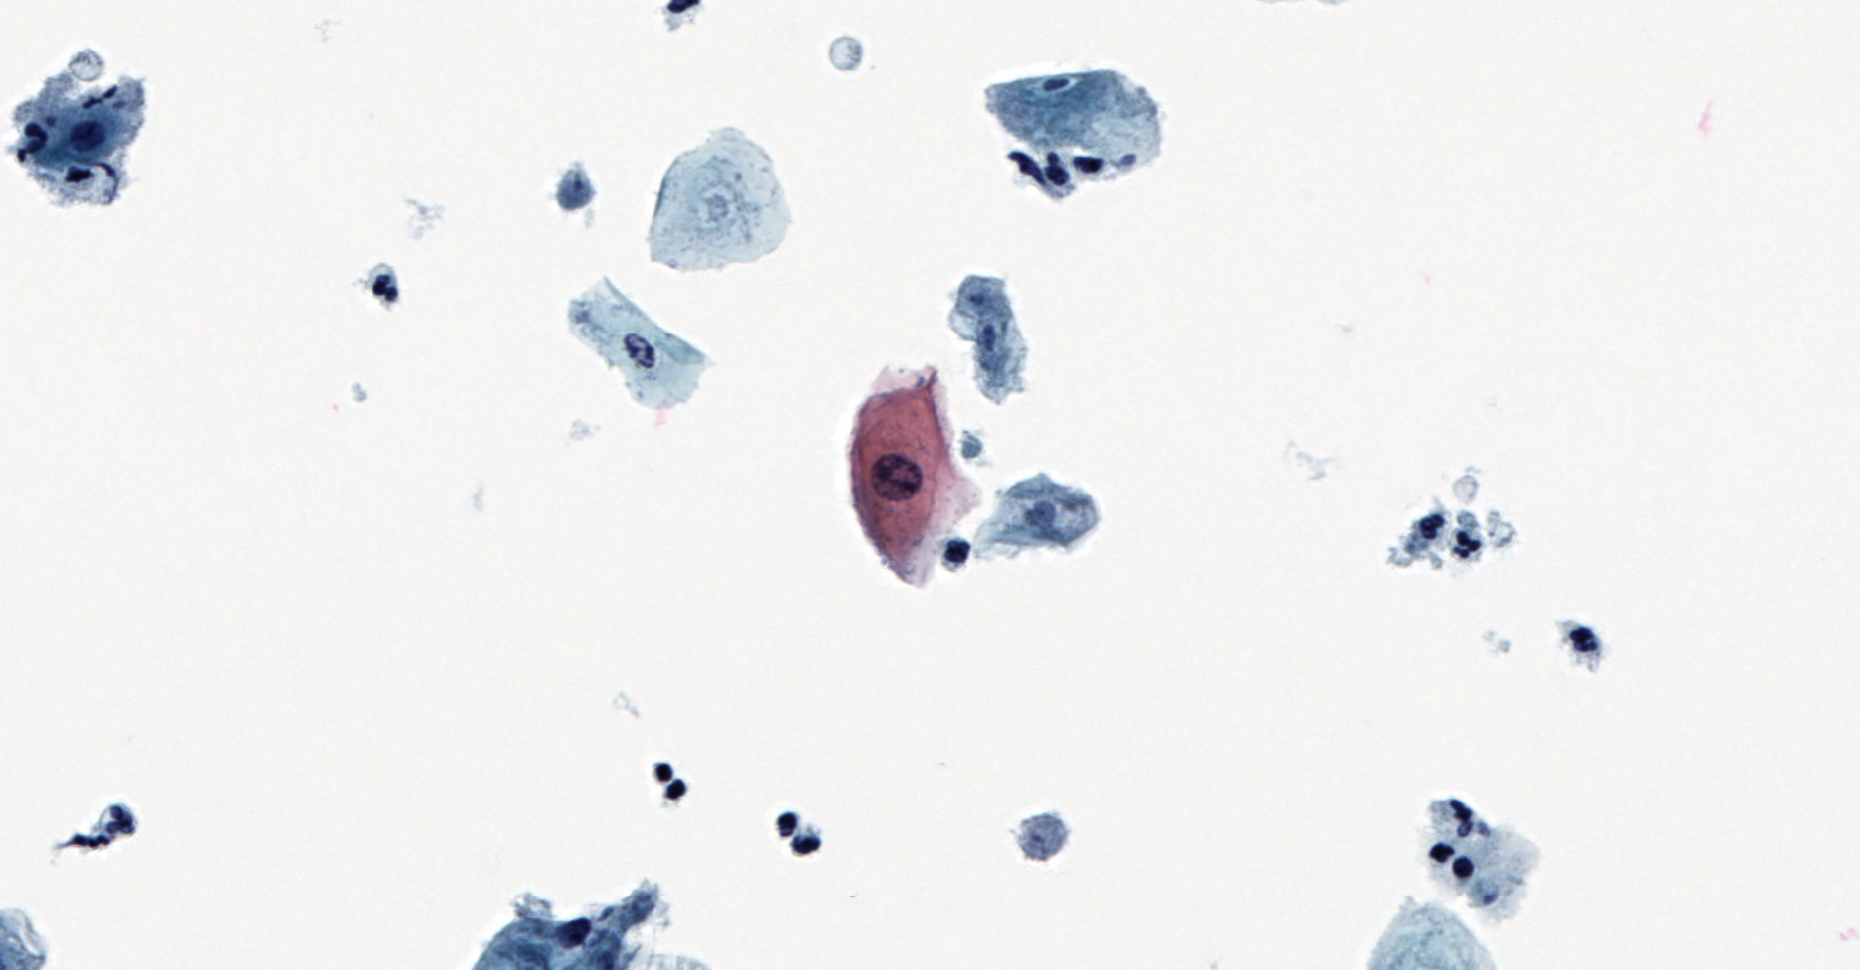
Pap test, light microscopy.
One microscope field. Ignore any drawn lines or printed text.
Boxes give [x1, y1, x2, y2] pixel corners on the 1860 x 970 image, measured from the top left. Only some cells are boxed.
1. Gardnerella vaginalis (shift in flora suggestive of bacterial vaginosis): [0, 23, 201, 232]
2. Trichomonas vaginalis: [522, 144, 608, 221]
3. Intermediate squamous cell(s): [529, 269, 749, 441]
4. Keratotic change: [810, 347, 979, 598]
5. Trichomonas vaginalis: [985, 773, 1067, 883]
6. Intermediate squamous cell(s): [990, 473, 1151, 560]